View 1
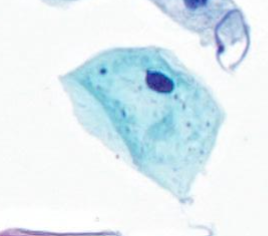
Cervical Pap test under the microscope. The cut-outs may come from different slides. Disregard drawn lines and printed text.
{"finding": "intermediate squamous cell(s)", "category": "normal cellular component"}
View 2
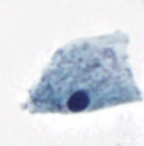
{"finding": "superficial squamous cell(s)", "category": "normal cellular component"}
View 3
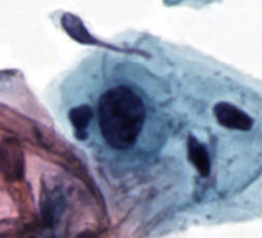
{"finding": "LSIL", "category": "epithelial cell abnormality, squamous"}
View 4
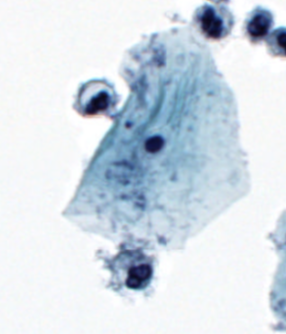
{"finding": "superficial squamous cell(s)", "category": "normal cellular component"}
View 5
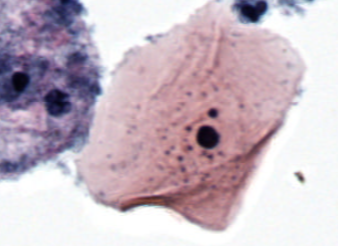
{"finding": "superficial squamous cell(s)", "category": "normal cellular component"}